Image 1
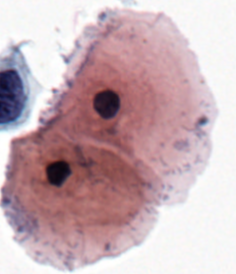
Cervical Pap test under the microscope.
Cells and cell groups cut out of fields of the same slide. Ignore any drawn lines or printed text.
Interpretation: superficial squamous cell(s).
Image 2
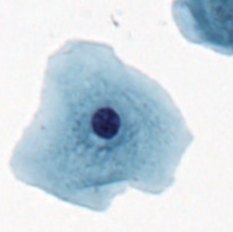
Seen here: intermediate squamous cell(s) (category: normal cellular component).
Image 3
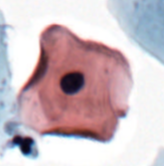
Read as superficial squamous cell(s).
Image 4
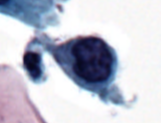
The finding here is HSIL.